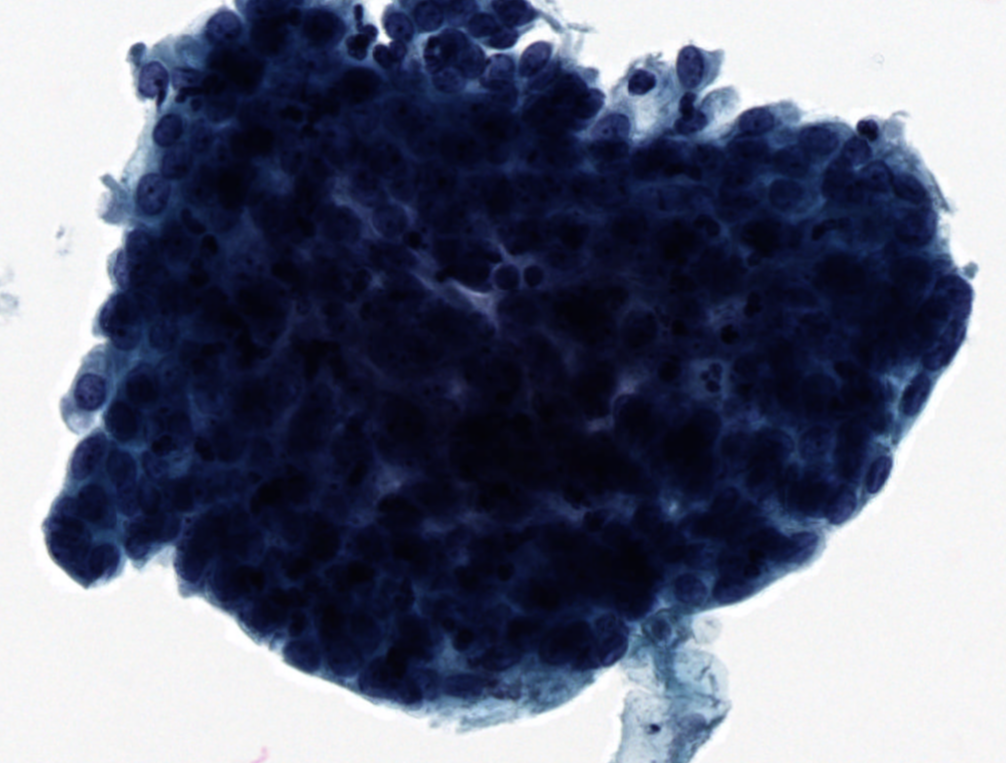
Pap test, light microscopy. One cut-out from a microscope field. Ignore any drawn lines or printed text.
Finding: endometrial cells